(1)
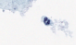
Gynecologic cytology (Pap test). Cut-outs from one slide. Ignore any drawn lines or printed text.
Finding: polymorphonuclear neutrophil(s)
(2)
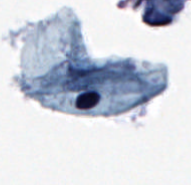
Finding: intermediate squamous cell(s)
Category: normal cellular component
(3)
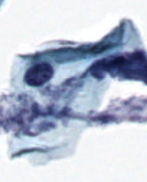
Finding: intermediate squamous cell(s)
Category: normal cellular component
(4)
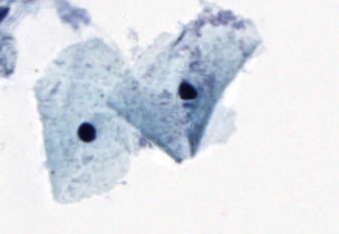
Finding: intermediate squamous cell(s)
Category: normal cellular component
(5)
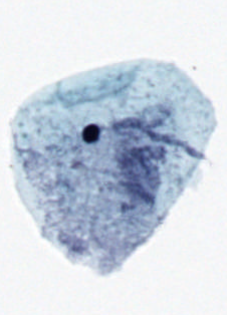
Finding: superficial squamous cell(s)
Category: normal cellular component
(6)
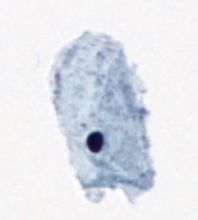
Finding: intermediate squamous cell(s)
Category: normal cellular component